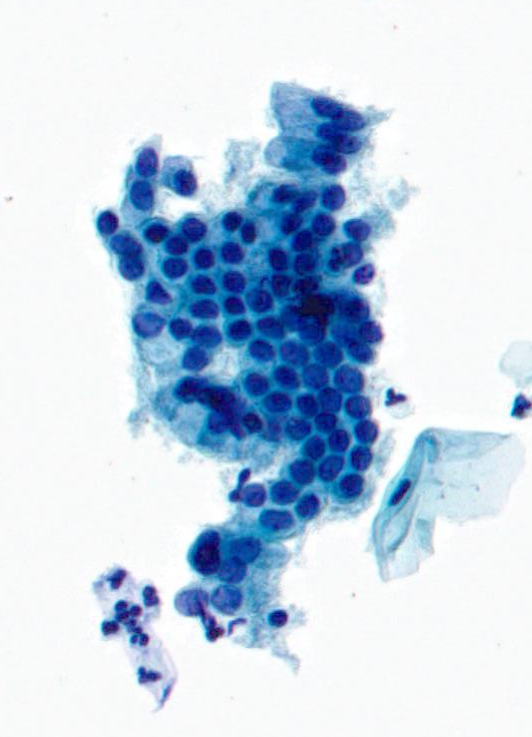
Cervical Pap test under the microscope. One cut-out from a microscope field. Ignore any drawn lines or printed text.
{"finding": "endocervical cell(s)", "category": "normal cellular component"}